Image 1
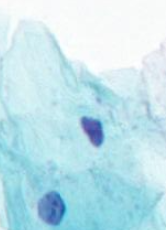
Cervical Pap test under the microscope.
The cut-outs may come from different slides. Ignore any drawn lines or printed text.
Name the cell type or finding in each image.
Interpretation: superficial squamous cell(s).
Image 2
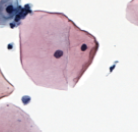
Superficial squamous cell(s). Category: normal cellular component.
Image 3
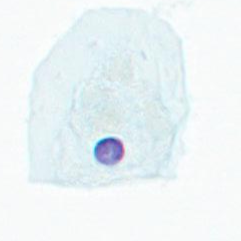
Intermediate squamous cell(s). Category: normal cellular component.
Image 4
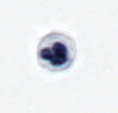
This shows neutrophil(s).
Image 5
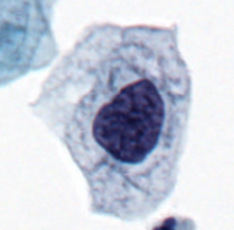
ASC-H.
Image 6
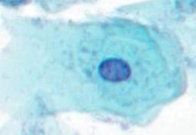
This shows intermediate squamous cell(s).